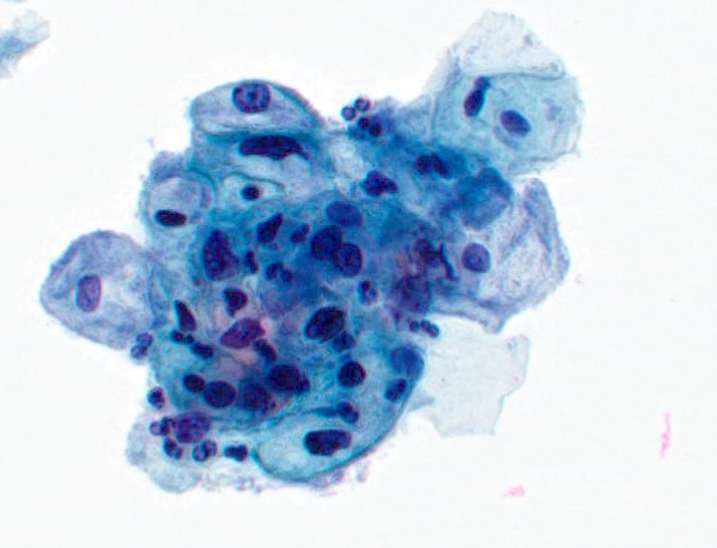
Cervical Pap test under the microscope.
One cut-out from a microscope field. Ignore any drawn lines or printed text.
Low-grade squamous intraepithelial lesion (LSIL). Category: epithelial cell abnormality, squamous.